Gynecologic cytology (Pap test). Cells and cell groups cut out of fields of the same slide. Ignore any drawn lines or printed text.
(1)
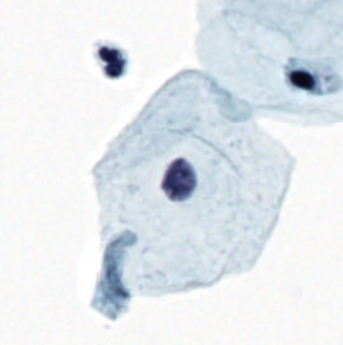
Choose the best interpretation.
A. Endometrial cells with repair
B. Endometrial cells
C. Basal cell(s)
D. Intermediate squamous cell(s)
D. Intermediate squamous cell(s)
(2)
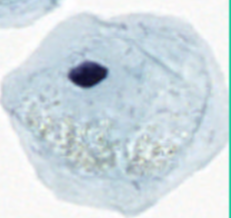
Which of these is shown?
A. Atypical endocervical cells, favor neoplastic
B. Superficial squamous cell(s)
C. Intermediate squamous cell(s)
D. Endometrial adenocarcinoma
C. Intermediate squamous cell(s)